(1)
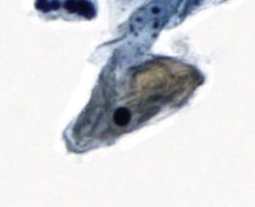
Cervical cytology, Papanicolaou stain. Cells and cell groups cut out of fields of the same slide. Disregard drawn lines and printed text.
{"finding": "superficial squamous cell(s)", "category": "normal cellular component"}
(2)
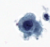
{"finding": "LSIL", "category": "epithelial cell abnormality, squamous"}
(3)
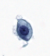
{"finding": "squamous metaplasia", "category": "non-neoplastic finding"}
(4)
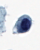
{"finding": "ASC-H", "category": "epithelial cell abnormality, squamous"}
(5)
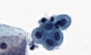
{"finding": "parabasal cell(s)", "category": "normal cellular component"}